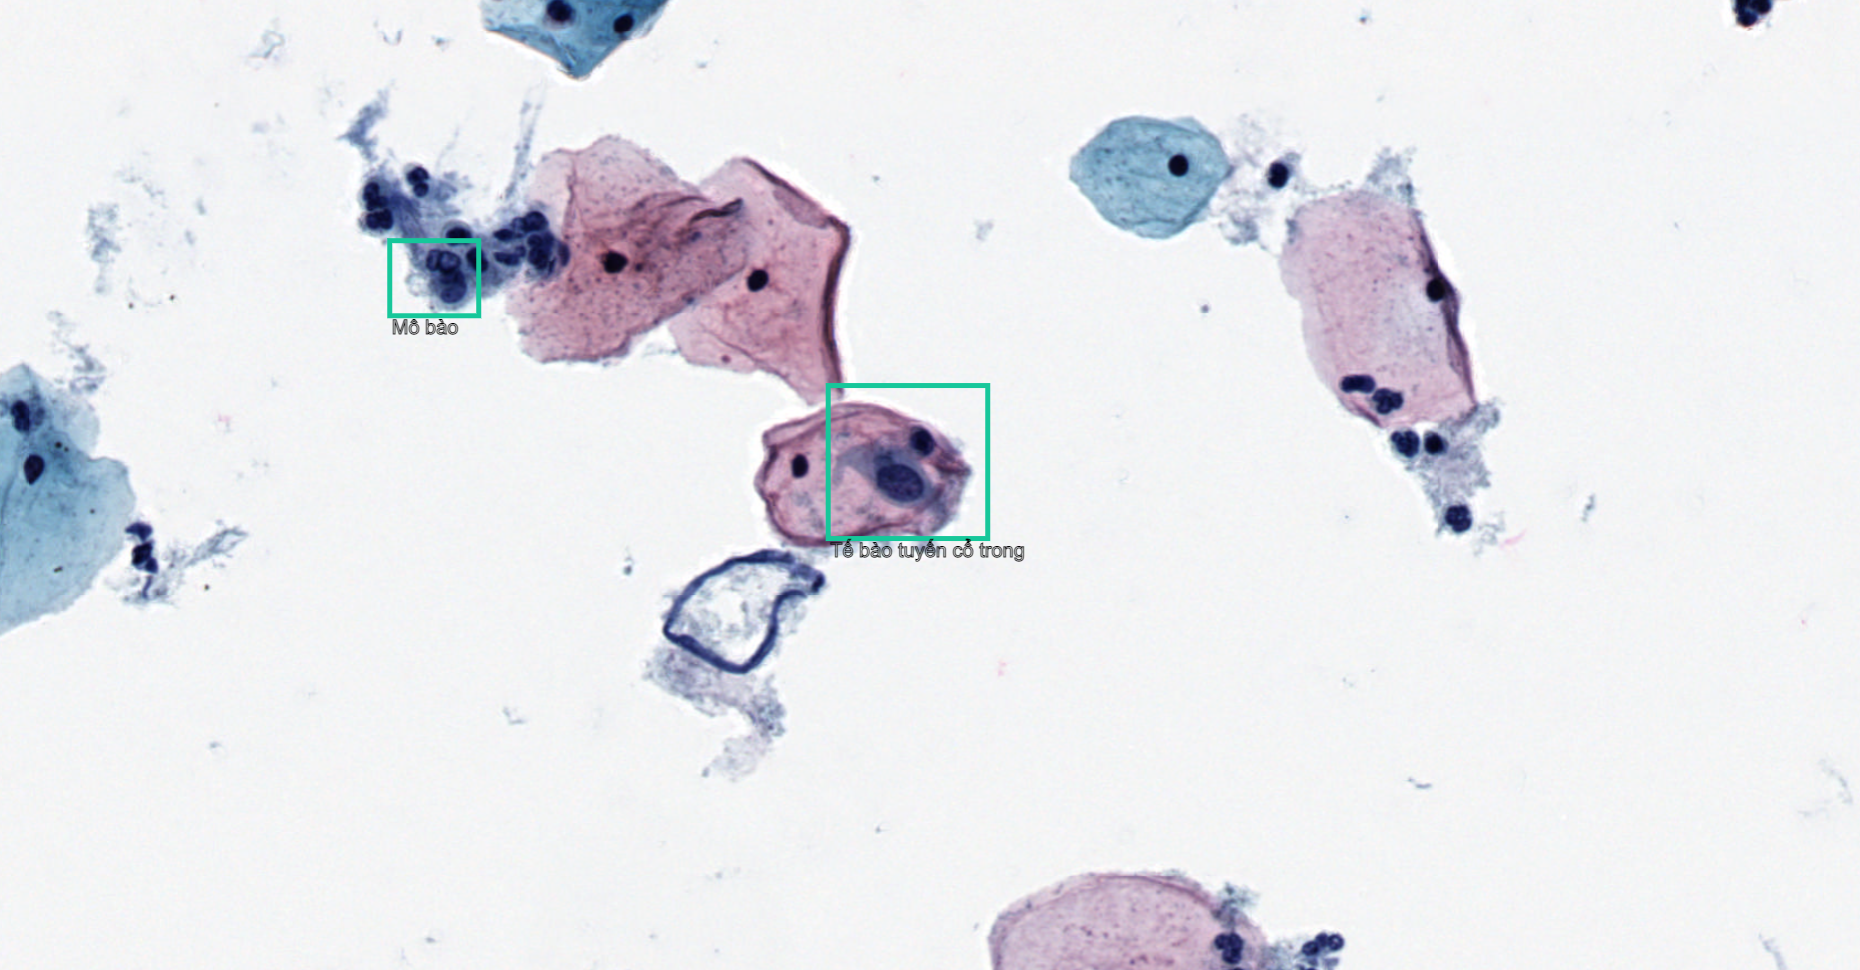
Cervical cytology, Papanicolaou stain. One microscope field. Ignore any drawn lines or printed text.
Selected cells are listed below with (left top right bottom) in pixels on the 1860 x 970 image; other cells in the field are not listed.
Polymorphonuclear neutrophil(s) at (107 497 192 589)
Superficial squamous cell(s) at (485 119 874 405)
Endocervical glandular cell(s) at (828 386 988 539)
Superficial squamous cell(s) at (1069 99 1224 270)
Polymorphonuclear neutrophil(s) at (1333 370 1510 565)